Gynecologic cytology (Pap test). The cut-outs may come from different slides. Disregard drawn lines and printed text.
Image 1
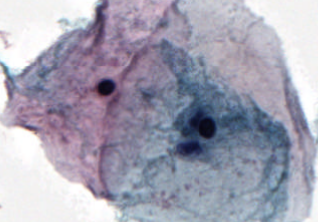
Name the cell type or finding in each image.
Superficial squamous cell(s). Category: normal cellular component.
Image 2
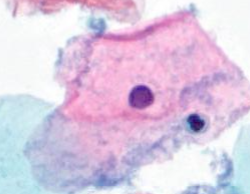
Interpretation: superficial squamous cell(s).
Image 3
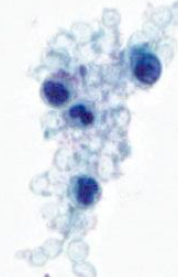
Neutrophil(s).
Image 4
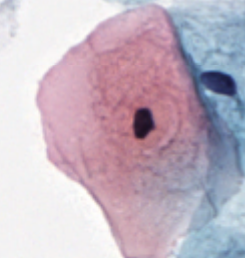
This shows superficial squamous cell(s).